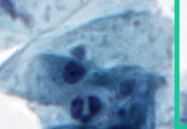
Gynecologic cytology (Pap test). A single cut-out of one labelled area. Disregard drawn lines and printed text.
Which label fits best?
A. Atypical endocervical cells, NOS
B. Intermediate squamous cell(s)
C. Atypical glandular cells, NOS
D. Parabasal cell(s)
B. Intermediate squamous cell(s)